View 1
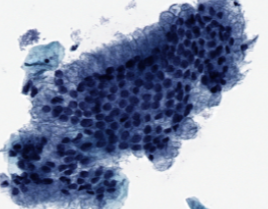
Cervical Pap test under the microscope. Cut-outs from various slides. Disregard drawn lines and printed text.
Finding: endocervical glandular cell(s)
Category: normal cellular component
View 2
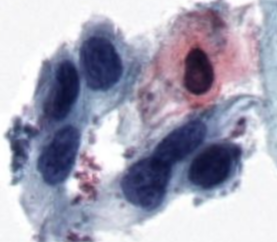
Finding: HSIL
Category: epithelial cell abnormality, squamous
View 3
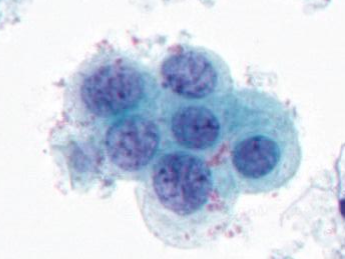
Finding: ASC-H
Category: epithelial cell abnormality, squamous
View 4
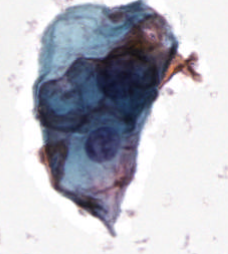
Finding: parabasal cell(s)
Category: normal cellular component
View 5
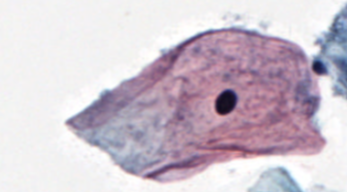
Finding: superficial squamous cell(s)
Category: normal cellular component